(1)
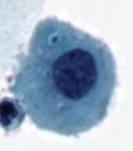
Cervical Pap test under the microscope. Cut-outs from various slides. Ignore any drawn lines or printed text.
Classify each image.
Seen here: squamous metaplasia (category: non-neoplastic finding).
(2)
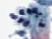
Neutrophil(s).
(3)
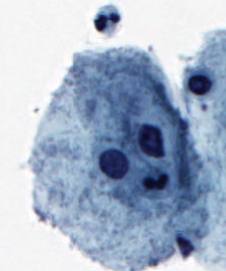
Read as intermediate squamous cell(s).
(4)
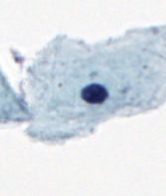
Intermediate squamous cell(s). Category: normal cellular component.
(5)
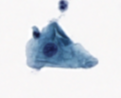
Seen here: intermediate squamous cell(s) (category: normal cellular component).